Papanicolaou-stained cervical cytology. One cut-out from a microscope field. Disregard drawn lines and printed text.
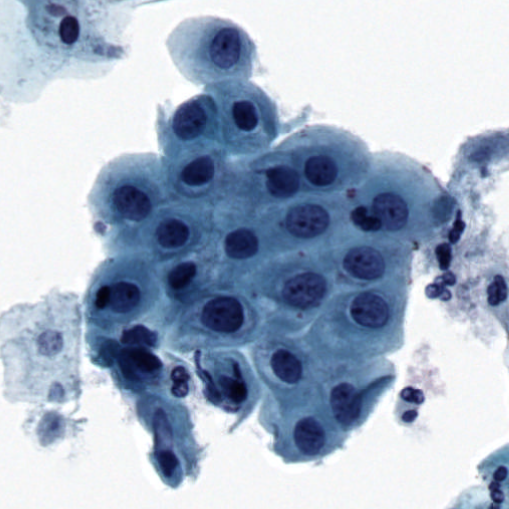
Interpretation: squamous metaplasia.